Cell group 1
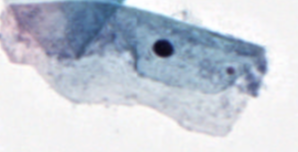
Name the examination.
Papanicolaou-stained cervical cytology.
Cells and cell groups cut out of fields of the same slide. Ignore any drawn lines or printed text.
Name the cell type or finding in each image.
This shows superficial squamous cell(s).
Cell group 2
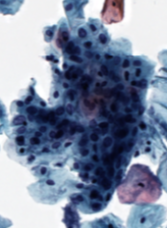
Read as endocervical cell(s).
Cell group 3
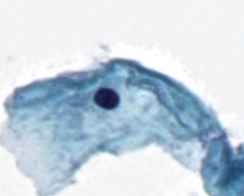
Interpretation: superficial squamous cell(s).
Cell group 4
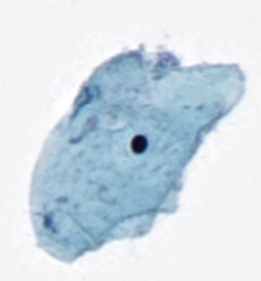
Superficial squamous cell(s). Category: normal cellular component.
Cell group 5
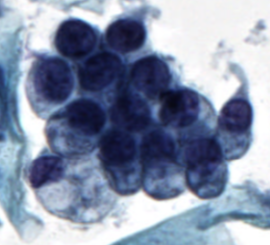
Read as endocervical cell(s).